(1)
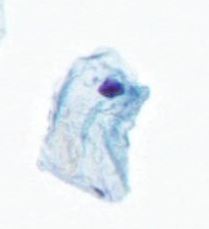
Papanicolaou-stained cervical cytology.
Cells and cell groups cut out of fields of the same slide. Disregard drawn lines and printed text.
Seen here: atypical squamous cells of undetermined significance (ASC-US) (category: epithelial cell abnormality, squamous).
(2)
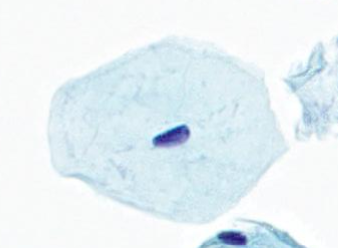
The finding here is superficial squamous cell(s).
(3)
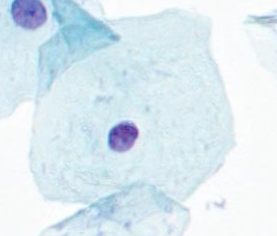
Interpretation: atypical squamous cells of undetermined significance (ASC-US).